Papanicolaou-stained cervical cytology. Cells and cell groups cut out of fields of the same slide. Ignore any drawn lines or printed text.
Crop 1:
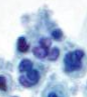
Interpretation: neutrophil(s).
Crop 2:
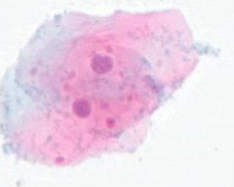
Interpretation: superficial squamous cell(s).